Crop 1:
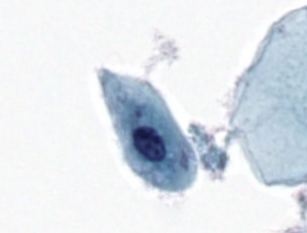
Papanicolaou-stained cervical cytology.
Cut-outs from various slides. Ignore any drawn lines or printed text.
Parabasal cell(s). Category: normal cellular component.
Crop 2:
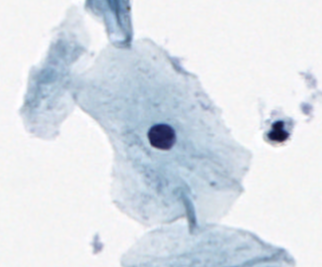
Read as superficial squamous cell(s).